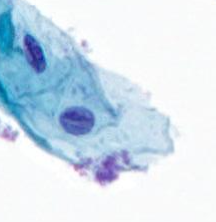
Cervical cytology, Papanicolaou stain.
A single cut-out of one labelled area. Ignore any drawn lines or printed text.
The finding here is intermediate squamous cell(s).